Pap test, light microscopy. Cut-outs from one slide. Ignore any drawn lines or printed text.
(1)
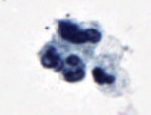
This shows polymorphonuclear neutrophil(s).
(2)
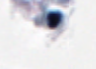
The finding here is polymorphonuclear neutrophil(s).
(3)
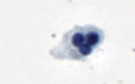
Polymorphonuclear neutrophil(s).
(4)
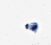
Read as polymorphonuclear neutrophil(s).
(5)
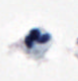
Read as polymorphonuclear neutrophil(s).
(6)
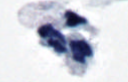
Polymorphonuclear neutrophil(s).
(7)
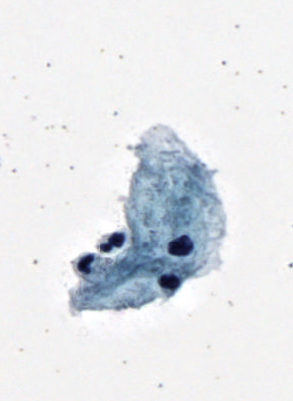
Interpretation: intermediate squamous cell(s).
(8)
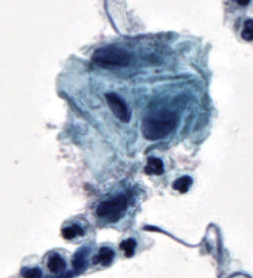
Read as intermediate squamous cell(s).